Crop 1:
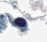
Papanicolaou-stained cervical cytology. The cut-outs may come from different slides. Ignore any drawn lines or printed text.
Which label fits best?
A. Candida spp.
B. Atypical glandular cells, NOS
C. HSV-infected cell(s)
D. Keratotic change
B. Atypical glandular cells, NOS
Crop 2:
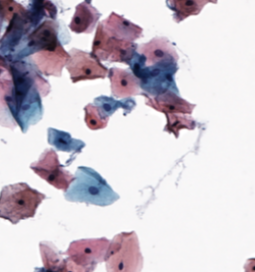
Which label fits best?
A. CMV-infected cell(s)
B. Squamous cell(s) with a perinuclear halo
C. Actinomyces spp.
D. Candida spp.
D. Candida spp.
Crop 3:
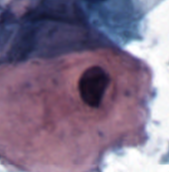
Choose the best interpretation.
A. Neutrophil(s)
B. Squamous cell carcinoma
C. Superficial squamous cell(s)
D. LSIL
C. Superficial squamous cell(s)